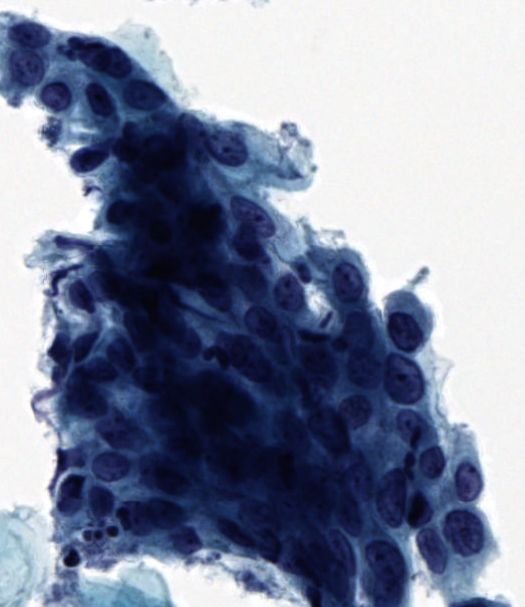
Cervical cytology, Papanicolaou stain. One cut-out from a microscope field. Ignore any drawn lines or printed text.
Seen here: high-grade squamous intraepithelial lesion (HSIL) (category: epithelial cell abnormality, squamous).